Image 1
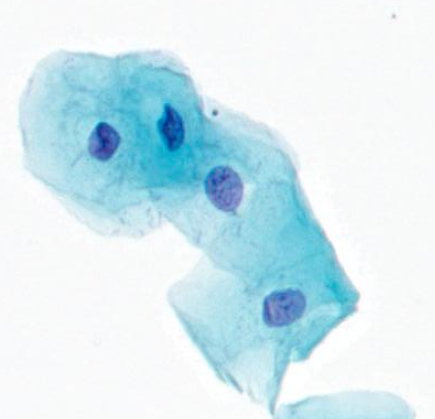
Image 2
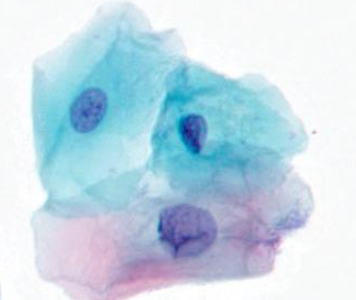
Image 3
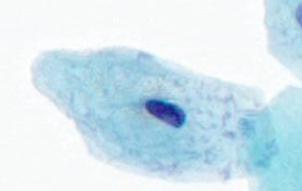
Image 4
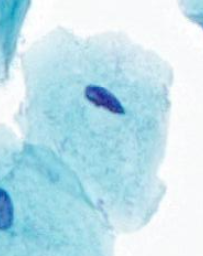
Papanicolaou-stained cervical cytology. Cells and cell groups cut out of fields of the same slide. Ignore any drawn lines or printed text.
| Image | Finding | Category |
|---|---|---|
| 1 | intermediate squamous cell(s) | normal cellular component |
| 2 | intermediate squamous cell(s) | normal cellular component |
| 3 | superficial squamous cell(s) | normal cellular component |
| 4 | superficial squamous cell(s) | normal cellular component |